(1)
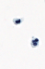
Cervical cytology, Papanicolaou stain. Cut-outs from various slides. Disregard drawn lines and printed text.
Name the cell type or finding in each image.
This shows polymorphonuclear neutrophil(s).
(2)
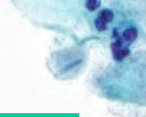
Seen here: Trichomonas vaginalis (category: organism).
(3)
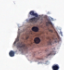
Read as superficial squamous cell(s).
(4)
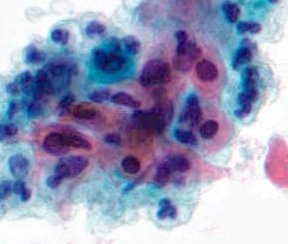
Squamous cell carcinoma. Category: epithelial cell abnormality, squamous.
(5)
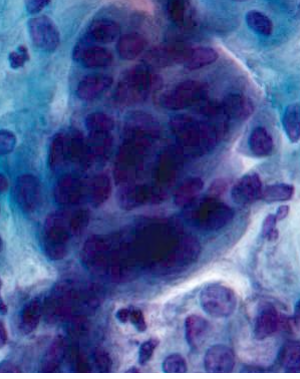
This shows endocervical cell(s).
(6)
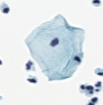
The finding here is intermediate squamous cell(s).
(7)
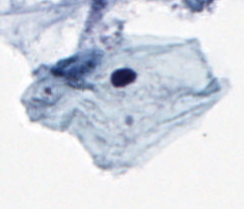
Seen here: intermediate squamous cell(s) (category: normal cellular component).
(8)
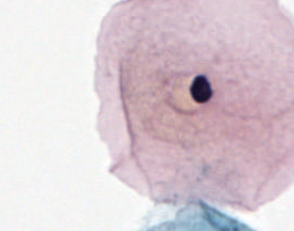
Interpretation: superficial squamous cell(s).